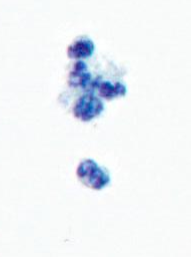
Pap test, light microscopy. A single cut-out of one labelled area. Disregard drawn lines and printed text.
This shows polymorphonuclear neutrophil(s).